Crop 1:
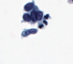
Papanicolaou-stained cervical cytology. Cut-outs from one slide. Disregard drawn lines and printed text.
Interpretation: high-grade squamous intraepithelial lesion (HSIL).
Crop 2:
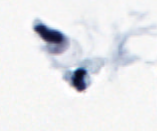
Read as polymorphonuclear neutrophil(s).
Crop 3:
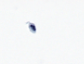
Read as polymorphonuclear neutrophil(s).
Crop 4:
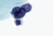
The finding here is high-grade squamous intraepithelial lesion (HSIL).